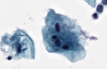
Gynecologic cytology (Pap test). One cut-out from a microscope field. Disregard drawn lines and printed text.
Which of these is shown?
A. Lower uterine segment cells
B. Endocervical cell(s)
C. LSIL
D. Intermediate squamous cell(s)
D. Intermediate squamous cell(s)